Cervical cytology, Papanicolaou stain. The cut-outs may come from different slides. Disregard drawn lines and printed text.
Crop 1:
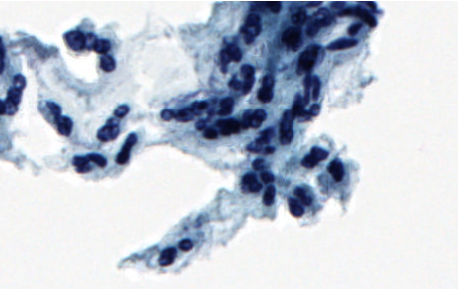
Neutrophil(s).
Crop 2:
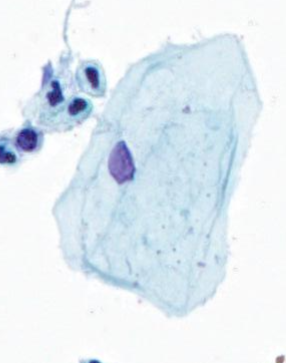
This shows intermediate squamous cell(s).
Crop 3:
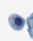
Read as parabasal cell(s).
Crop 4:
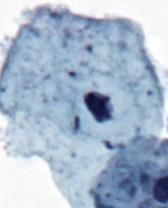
Interpretation: superficial squamous cell(s).
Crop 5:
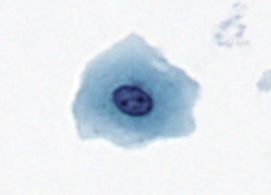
This shows intermediate squamous cell(s).
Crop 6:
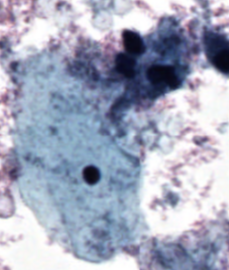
Read as superficial squamous cell(s).
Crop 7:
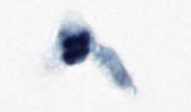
This shows neutrophil(s).
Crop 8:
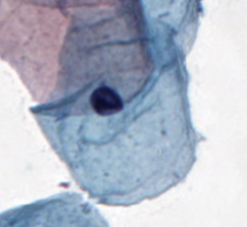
Intermediate squamous cell(s).